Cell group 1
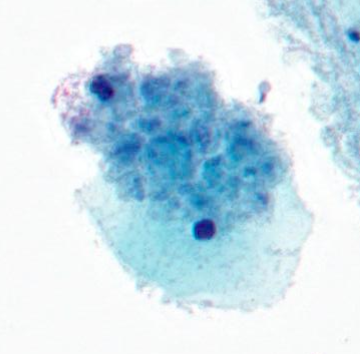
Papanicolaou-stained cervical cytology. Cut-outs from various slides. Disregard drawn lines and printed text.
Finding: Trichomonas vaginalis
Category: organism
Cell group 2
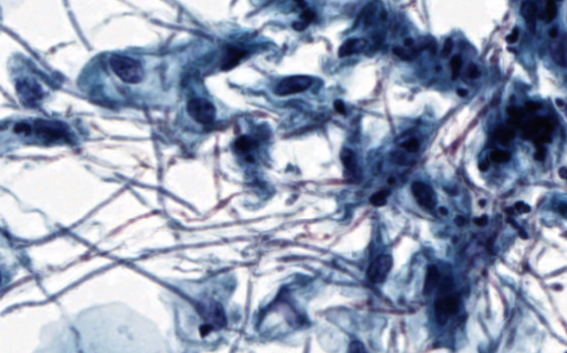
Finding: fungal organisms morphologically consistent with Candida spp.
Category: organism
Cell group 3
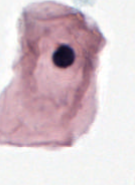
Finding: superficial squamous cell(s)
Category: normal cellular component
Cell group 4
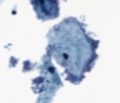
Finding: shift in flora suggestive of bacterial vaginosis
Category: organism
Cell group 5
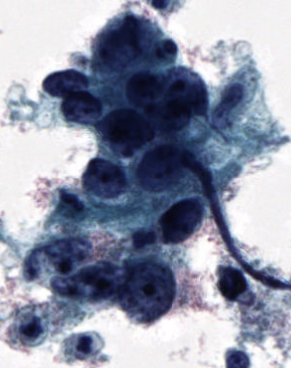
Finding: adenocarcinoma, NOS
Category: epithelial cell abnormality, glandular